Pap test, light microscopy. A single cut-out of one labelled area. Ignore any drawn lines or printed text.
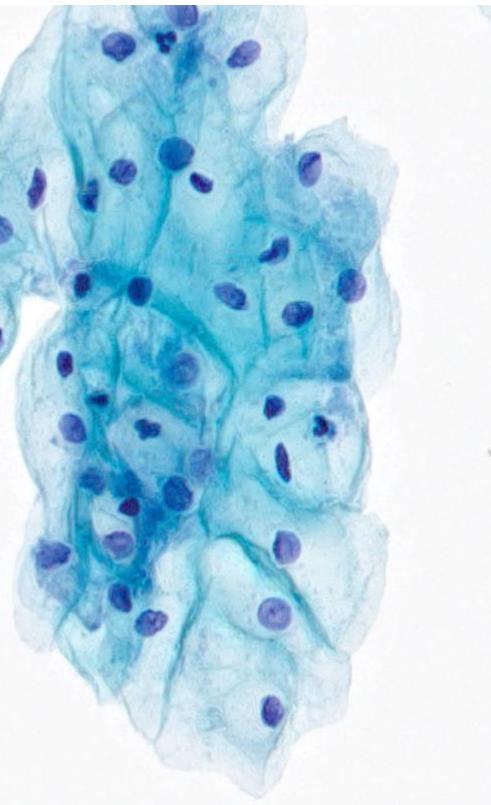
{"finding": "intermediate squamous cell(s)", "category": "normal cellular component"}